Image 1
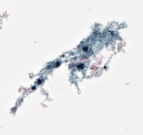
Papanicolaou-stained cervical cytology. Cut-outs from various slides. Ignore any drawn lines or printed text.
Interpretation: Candida spp.
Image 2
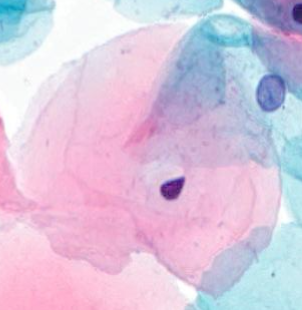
The finding here is superficial squamous cell(s).
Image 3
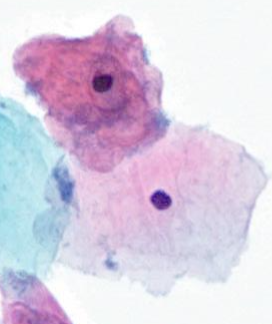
Superficial squamous cell(s).